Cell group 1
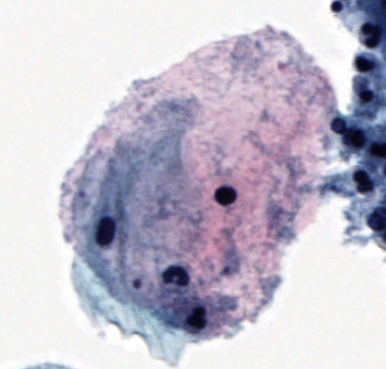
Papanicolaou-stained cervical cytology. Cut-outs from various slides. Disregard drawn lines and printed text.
Finding: Gardnerella vaginalis (shift in flora suggestive of bacterial vaginosis)
Category: organism
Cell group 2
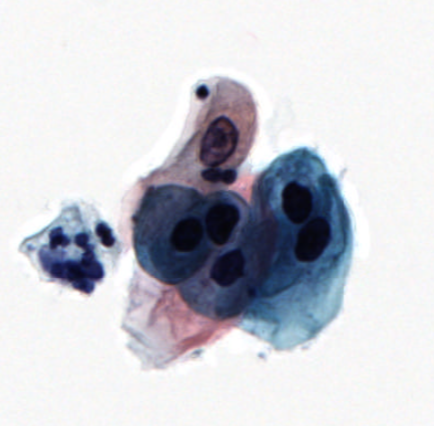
Finding: ASC-US
Category: epithelial cell abnormality, squamous
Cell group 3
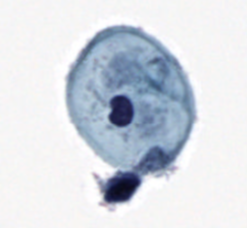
Finding: superficial squamous cell(s)
Category: normal cellular component
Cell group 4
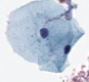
Finding: intermediate squamous cell(s)
Category: normal cellular component
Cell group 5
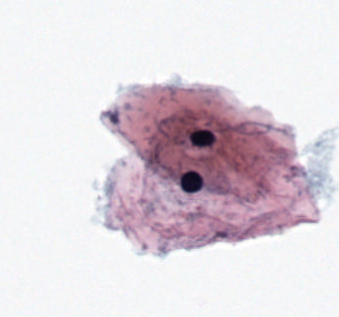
Finding: superficial squamous cell(s)
Category: normal cellular component